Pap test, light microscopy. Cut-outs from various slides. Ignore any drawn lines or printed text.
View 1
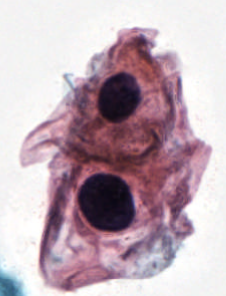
{"finding": "LSIL", "category": "epithelial cell abnormality, squamous"}
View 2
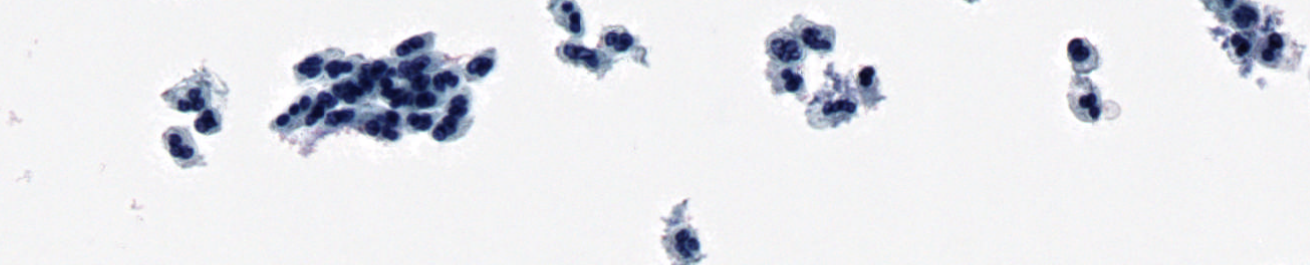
{"finding": "neutrophil(s)"}
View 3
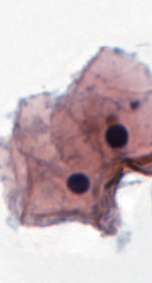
{"finding": "superficial squamous cell(s)", "category": "normal cellular component"}
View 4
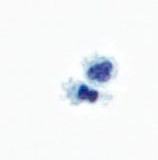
{"finding": "neutrophil(s)"}
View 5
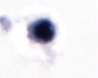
{"finding": "neutrophil(s)"}
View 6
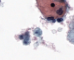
{"finding": "Trichomonas vaginalis", "category": "organism"}
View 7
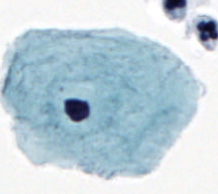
{"finding": "intermediate squamous cell(s)", "category": "normal cellular component"}
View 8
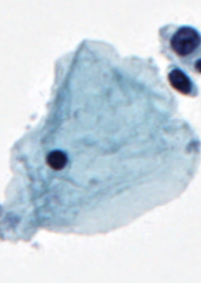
{"finding": "superficial squamous cell(s)", "category": "normal cellular component"}